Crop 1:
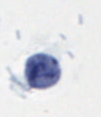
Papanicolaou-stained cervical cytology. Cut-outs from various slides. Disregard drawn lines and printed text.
Finding: lymphocyte(s)
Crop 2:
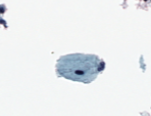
Finding: superficial squamous cell(s)
Category: normal cellular component
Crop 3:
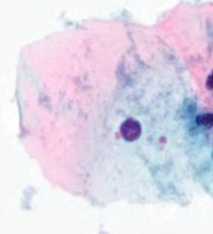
Finding: superficial squamous cell(s)
Category: normal cellular component
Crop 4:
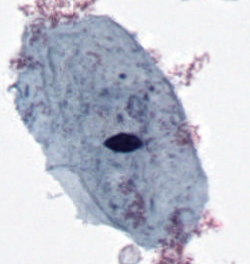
Finding: intermediate squamous cell(s)
Category: normal cellular component